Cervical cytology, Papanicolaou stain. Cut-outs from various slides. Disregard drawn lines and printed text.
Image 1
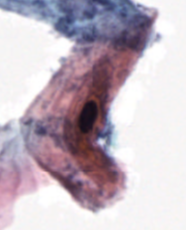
Seen here: superficial squamous cell(s) (category: normal cellular component).
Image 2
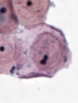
Interpretation: superficial squamous cell(s).
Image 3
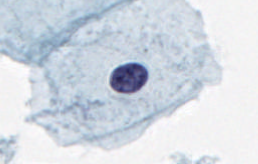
Intermediate squamous cell(s). Category: normal cellular component.